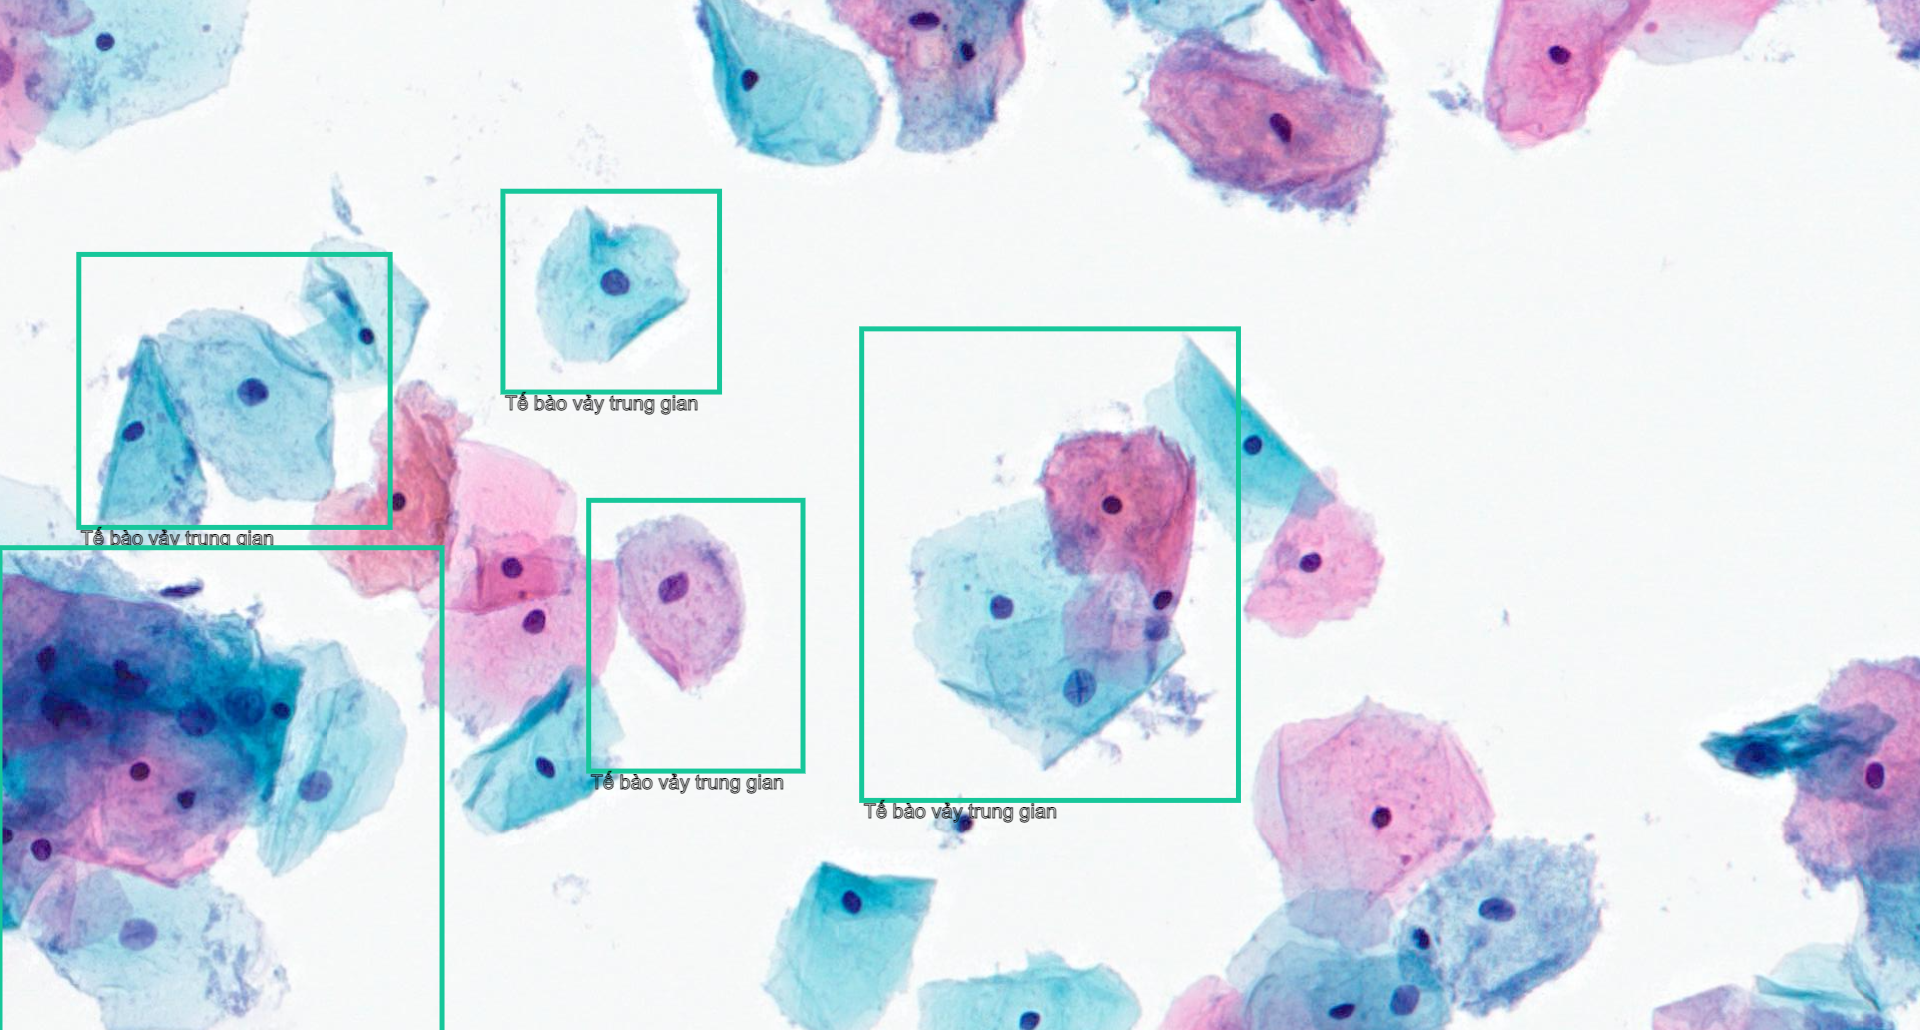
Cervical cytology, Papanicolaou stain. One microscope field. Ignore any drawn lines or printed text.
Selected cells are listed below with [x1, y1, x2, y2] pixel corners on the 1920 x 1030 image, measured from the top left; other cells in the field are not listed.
- [0, 548, 442, 1030]: intermediate squamous cell(s)
- [79, 254, 390, 527]: intermediate squamous cell(s)
- [503, 191, 720, 392]: intermediate squamous cell(s)
- [686, 0, 898, 209]: superficial squamous cell(s)
- [744, 841, 943, 1030]: superficial squamous cell(s)
- [862, 329, 1238, 800]: intermediate squamous cell(s)
- [1128, 20, 1414, 254]: Gardnerella vaginalis (shift in flora suggestive of bacterial vaginosis)
- [1399, 823, 1622, 1030]: Gardnerella vaginalis (shift in flora suggestive of bacterial vaginosis)